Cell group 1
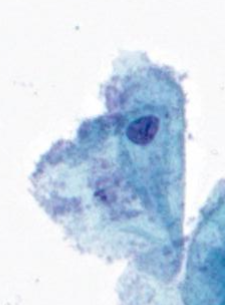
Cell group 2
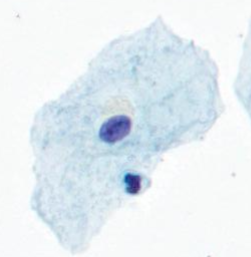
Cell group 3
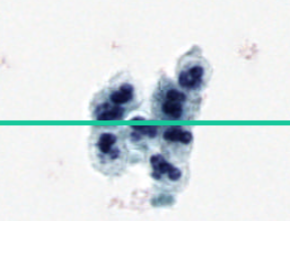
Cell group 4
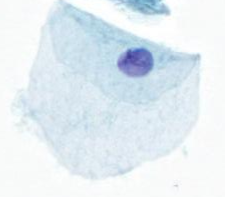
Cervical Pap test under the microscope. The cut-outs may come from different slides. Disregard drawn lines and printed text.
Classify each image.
Cell group 1: shift in flora suggestive of bacterial vaginosis
Cell group 2: intermediate squamous cell(s)
Cell group 3: neutrophil(s)
Cell group 4: intermediate squamous cell(s)